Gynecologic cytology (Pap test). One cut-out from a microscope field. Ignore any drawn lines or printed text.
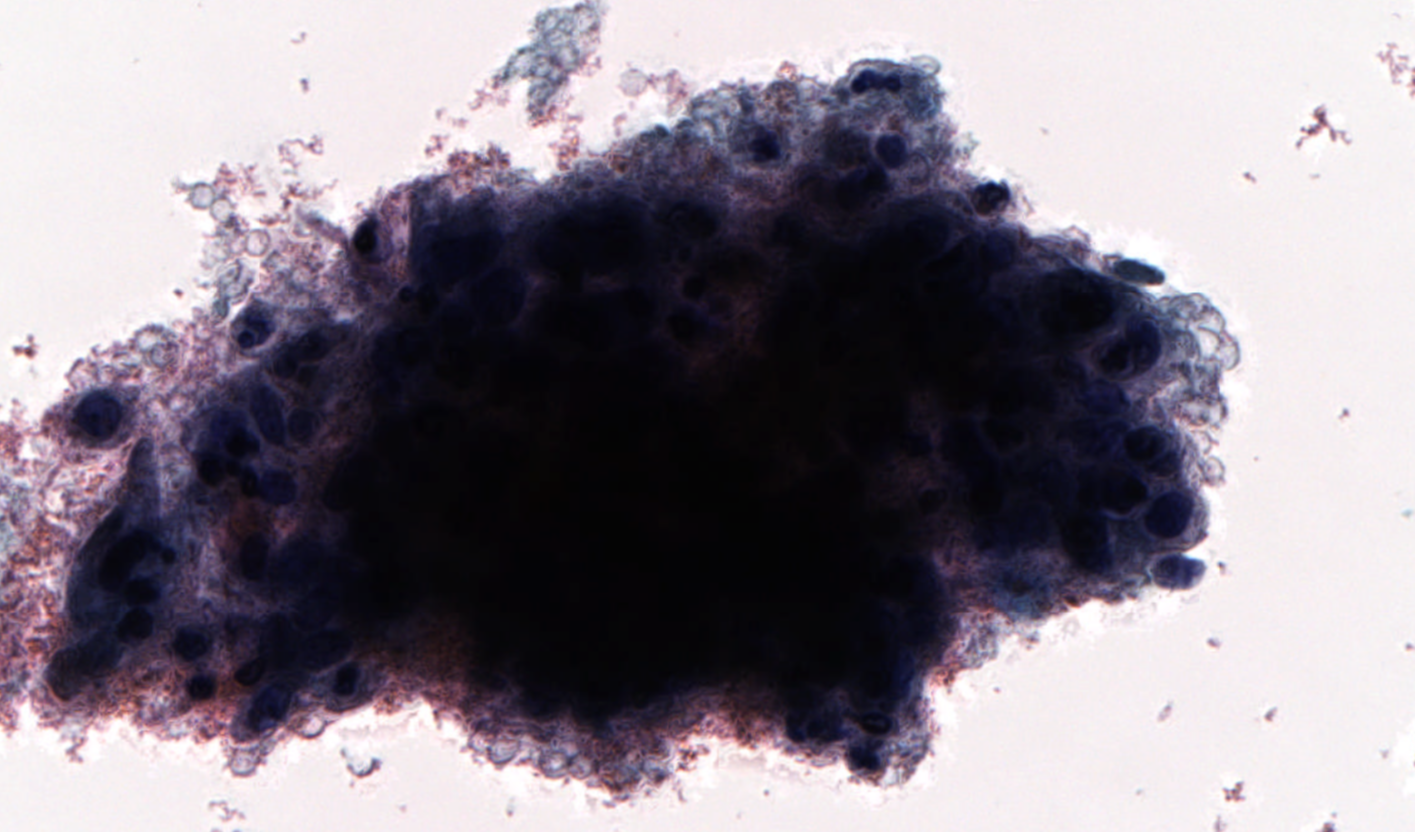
Finding: squamous cell carcinoma
Category: epithelial cell abnormality, squamous